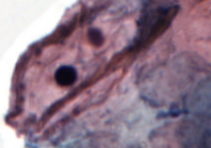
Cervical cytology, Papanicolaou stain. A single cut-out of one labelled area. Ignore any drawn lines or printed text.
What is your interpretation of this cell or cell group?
This shows superficial squamous cell(s).